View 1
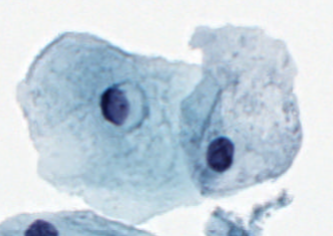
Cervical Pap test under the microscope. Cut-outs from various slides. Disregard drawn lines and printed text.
The finding here is intermediate squamous cell(s).
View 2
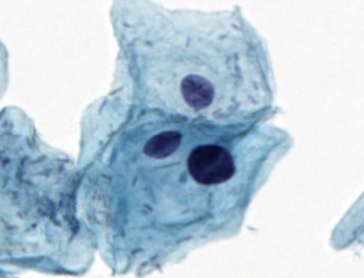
ASC-US. Category: epithelial cell abnormality, squamous.
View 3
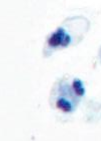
The finding here is polymorphonuclear neutrophil(s).
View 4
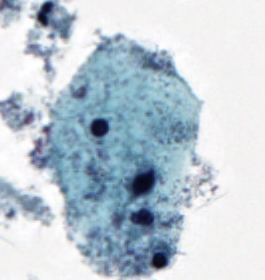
This shows superficial squamous cell(s).
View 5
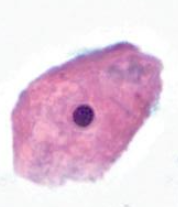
Seen here: superficial squamous cell(s) (category: normal cellular component).
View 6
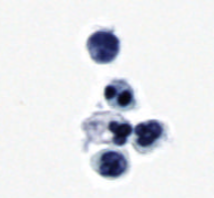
Polymorphonuclear neutrophil(s).
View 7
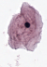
Read as superficial squamous cell(s).
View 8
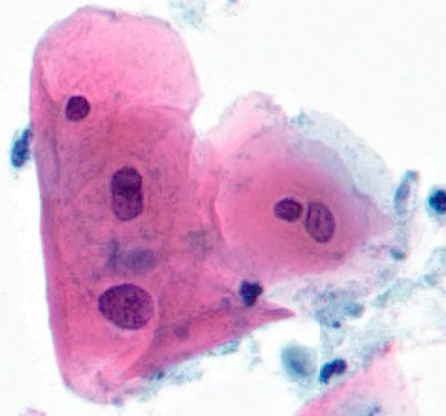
This shows ASC-US.